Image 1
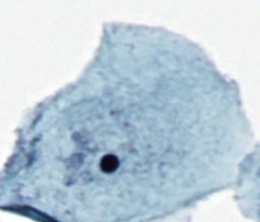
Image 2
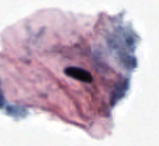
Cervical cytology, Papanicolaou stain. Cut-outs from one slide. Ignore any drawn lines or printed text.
Image 1: superficial squamous cell(s)
Image 2: superficial squamous cell(s)